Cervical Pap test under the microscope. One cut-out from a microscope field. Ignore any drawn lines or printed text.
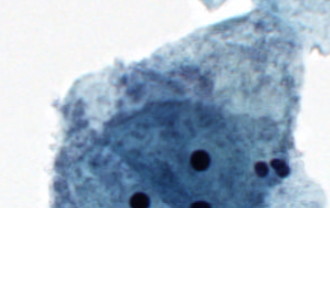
The finding here is shift in flora suggestive of bacterial vaginosis.